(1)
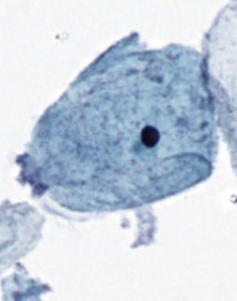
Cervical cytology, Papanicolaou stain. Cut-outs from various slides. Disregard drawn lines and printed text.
Seen here: superficial squamous cell(s) (category: normal cellular component).
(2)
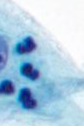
Polymorphonuclear neutrophil(s).